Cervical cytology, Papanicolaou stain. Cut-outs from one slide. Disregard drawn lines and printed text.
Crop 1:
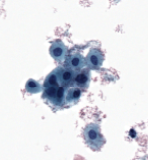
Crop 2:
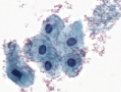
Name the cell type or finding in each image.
Crop 1: squamous metaplasia
Crop 2: squamous metaplasia